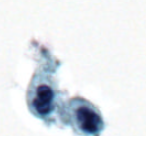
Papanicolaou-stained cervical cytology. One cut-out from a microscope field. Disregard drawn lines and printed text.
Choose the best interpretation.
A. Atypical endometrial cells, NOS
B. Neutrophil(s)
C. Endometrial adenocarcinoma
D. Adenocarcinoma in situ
B. Neutrophil(s)